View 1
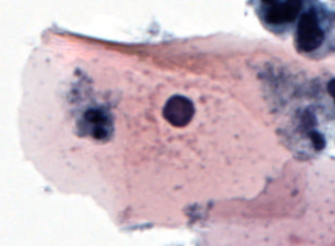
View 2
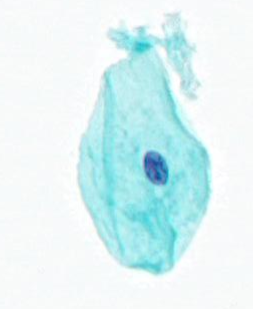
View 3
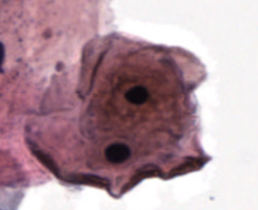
Cervical Pap test under the microscope.
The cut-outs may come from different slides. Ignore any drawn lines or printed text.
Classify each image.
View 1: superficial squamous cell(s)
View 2: intermediate squamous cell(s)
View 3: superficial squamous cell(s)